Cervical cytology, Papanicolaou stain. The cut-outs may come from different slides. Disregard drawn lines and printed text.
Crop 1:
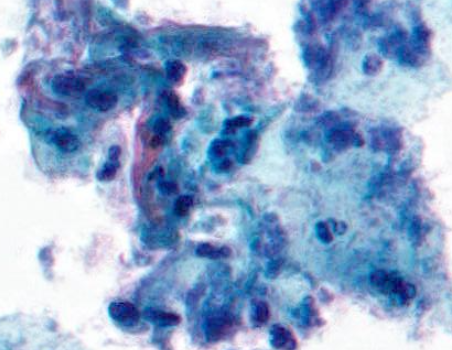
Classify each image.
Gardnerella vaginalis.
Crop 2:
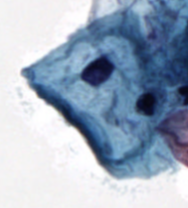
Seen here: intermediate squamous cell(s) (category: normal cellular component).
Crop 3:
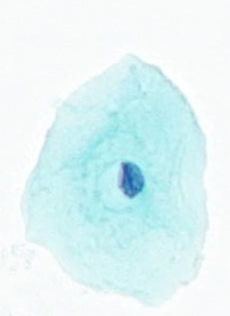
Intermediate squamous cell(s). Category: normal cellular component.
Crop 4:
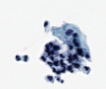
This shows polymorphonuclear neutrophil(s).